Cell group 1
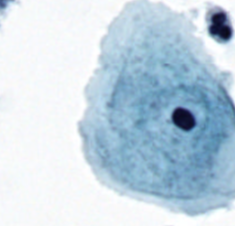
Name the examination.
Gynecologic cytology (Pap test).
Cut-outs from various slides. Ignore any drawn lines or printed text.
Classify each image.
Superficial squamous cell(s). Category: normal cellular component.
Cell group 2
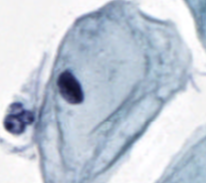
This shows superficial squamous cell(s).
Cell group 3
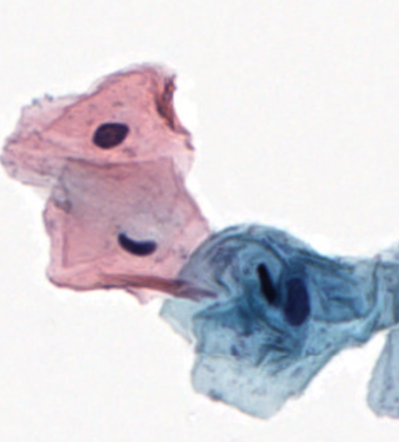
This shows superficial squamous cell(s).
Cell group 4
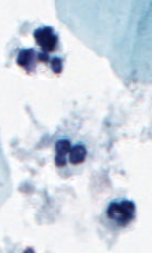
Read as neutrophil(s).